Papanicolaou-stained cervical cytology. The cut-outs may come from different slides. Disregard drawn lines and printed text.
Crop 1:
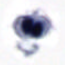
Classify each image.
Interpretation: polymorphonuclear neutrophil(s).
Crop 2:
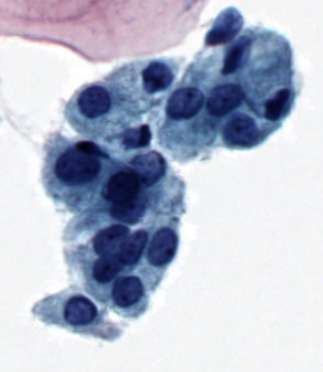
This shows endocervical cell(s).
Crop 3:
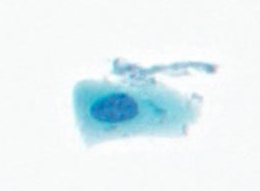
The finding here is squamous metaplasia.
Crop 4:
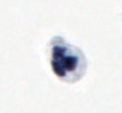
Polymorphonuclear neutrophil(s).
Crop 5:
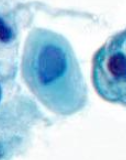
Interpretation: squamous metaplasia.